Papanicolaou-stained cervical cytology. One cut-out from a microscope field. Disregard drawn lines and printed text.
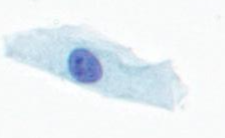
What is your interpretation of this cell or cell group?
Intermediate squamous cell(s). Category: normal cellular component.